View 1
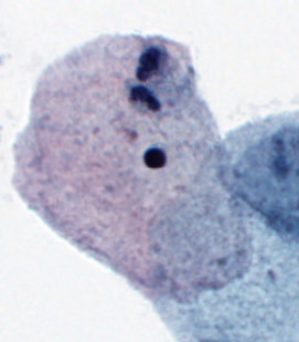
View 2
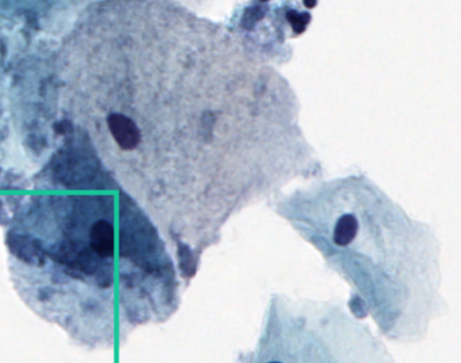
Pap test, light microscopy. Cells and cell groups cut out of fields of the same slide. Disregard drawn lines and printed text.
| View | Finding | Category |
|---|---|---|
| 1 | shift in flora suggestive of bacterial vaginosis | organism |
| 2 | shift in flora suggestive of bacterial vaginosis | organism |